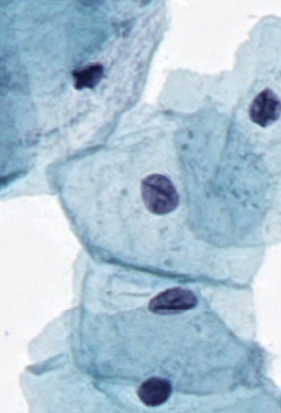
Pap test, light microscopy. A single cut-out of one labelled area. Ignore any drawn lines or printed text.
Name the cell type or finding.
Interpretation: intermediate squamous cell(s).